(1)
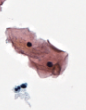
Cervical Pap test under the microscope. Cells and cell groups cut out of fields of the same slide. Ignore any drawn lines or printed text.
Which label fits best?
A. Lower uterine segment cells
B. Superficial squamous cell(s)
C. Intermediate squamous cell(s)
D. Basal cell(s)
B. Superficial squamous cell(s)
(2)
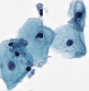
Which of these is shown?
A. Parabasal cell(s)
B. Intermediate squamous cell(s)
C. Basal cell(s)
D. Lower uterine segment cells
B. Intermediate squamous cell(s)